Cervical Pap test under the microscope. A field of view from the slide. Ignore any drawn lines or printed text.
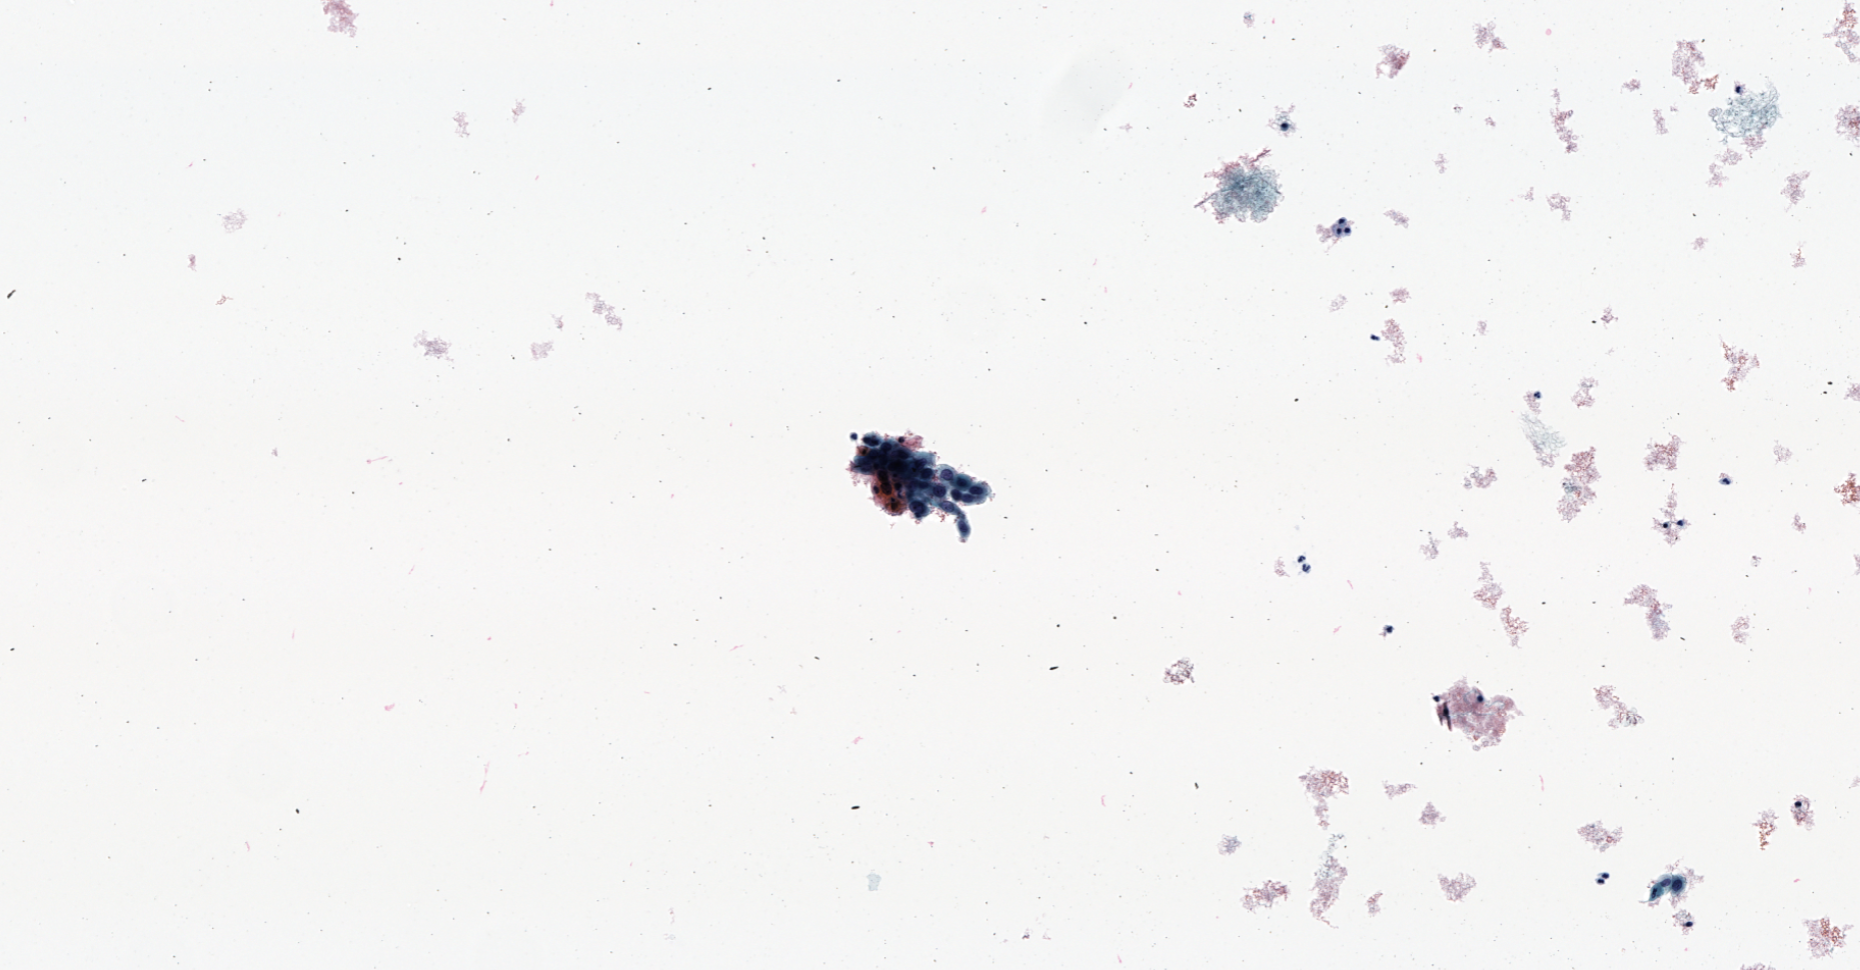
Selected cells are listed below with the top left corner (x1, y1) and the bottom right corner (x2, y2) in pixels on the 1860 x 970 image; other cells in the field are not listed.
HSIL at x1=794, y1=384, x2=1061, y2=645